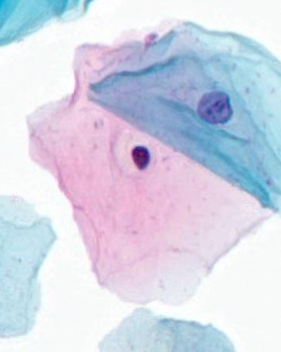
Gynecologic cytology (Pap test).
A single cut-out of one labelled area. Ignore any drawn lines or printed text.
Superficial squamous cell(s). Category: normal cellular component.